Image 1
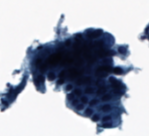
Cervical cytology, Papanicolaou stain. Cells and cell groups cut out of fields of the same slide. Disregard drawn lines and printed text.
Endocervical cell(s). Category: normal cellular component.
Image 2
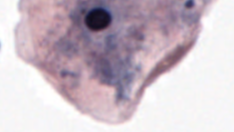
Read as superficial squamous cell(s).
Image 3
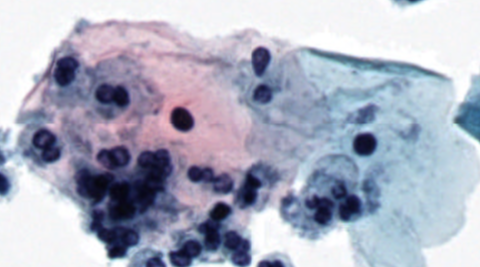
Superficial squamous cell(s). Category: normal cellular component.
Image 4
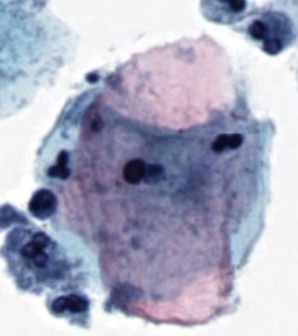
Superficial squamous cell(s). Category: normal cellular component.
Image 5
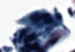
Read as endocervical cell(s).
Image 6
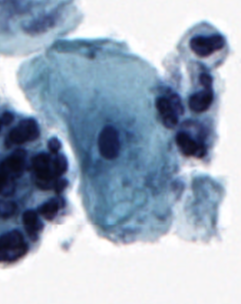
Read as intermediate squamous cell(s).